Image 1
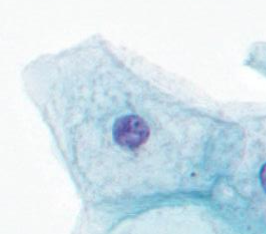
Cervical cytology, Papanicolaou stain.
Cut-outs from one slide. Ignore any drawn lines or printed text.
{"finding": "intermediate squamous cell(s)", "category": "normal cellular component"}
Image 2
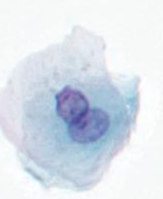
{"finding": "intermediate squamous cell(s)", "category": "normal cellular component"}
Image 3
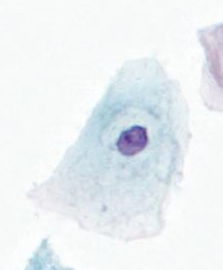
{"finding": "intermediate squamous cell(s)", "category": "normal cellular component"}
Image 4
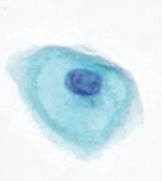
{"finding": "intermediate squamous cell(s)", "category": "normal cellular component"}
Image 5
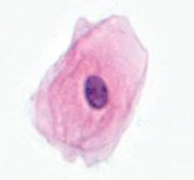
{"finding": "keratotic change", "category": "non-neoplastic finding"}
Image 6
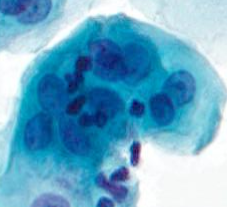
{"finding": "squamous metaplasia", "category": "non-neoplastic finding"}